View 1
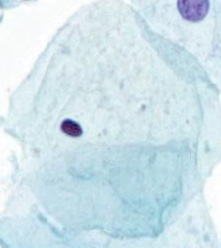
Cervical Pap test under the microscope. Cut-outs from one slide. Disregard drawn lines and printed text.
Finding: superficial squamous cell(s)
Category: normal cellular component
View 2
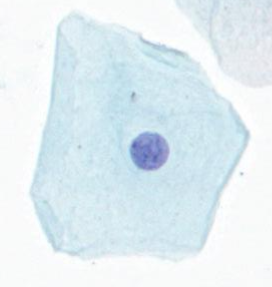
Finding: intermediate squamous cell(s)
Category: normal cellular component
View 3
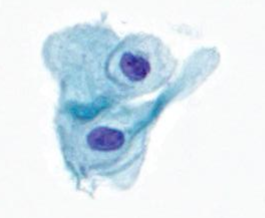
Finding: squamous metaplasia
Category: non-neoplastic finding
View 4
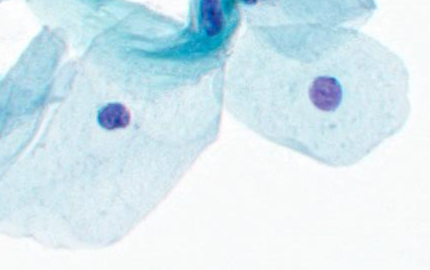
Finding: intermediate squamous cell(s)
Category: normal cellular component
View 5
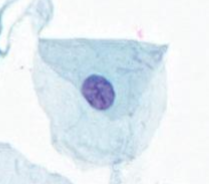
Finding: intermediate squamous cell(s)
Category: normal cellular component
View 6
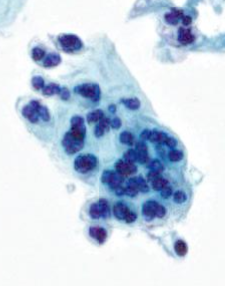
Finding: neutrophil(s)